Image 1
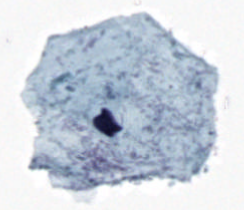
Pap test, light microscopy.
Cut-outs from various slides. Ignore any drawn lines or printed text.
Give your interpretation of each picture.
This shows superficial squamous cell(s).
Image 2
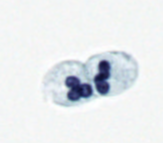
The finding here is neutrophil(s).